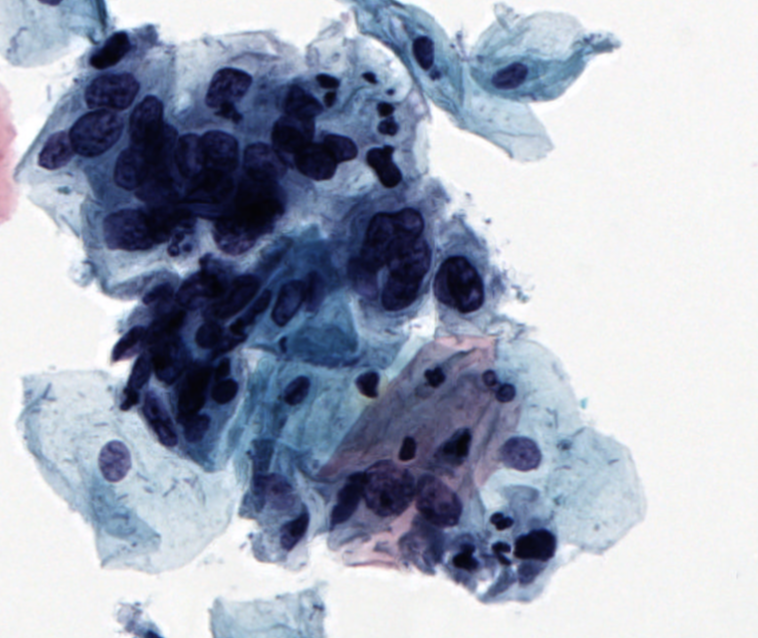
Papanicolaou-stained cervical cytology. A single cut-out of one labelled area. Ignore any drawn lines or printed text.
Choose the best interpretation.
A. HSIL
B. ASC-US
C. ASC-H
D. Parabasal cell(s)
A. HSIL